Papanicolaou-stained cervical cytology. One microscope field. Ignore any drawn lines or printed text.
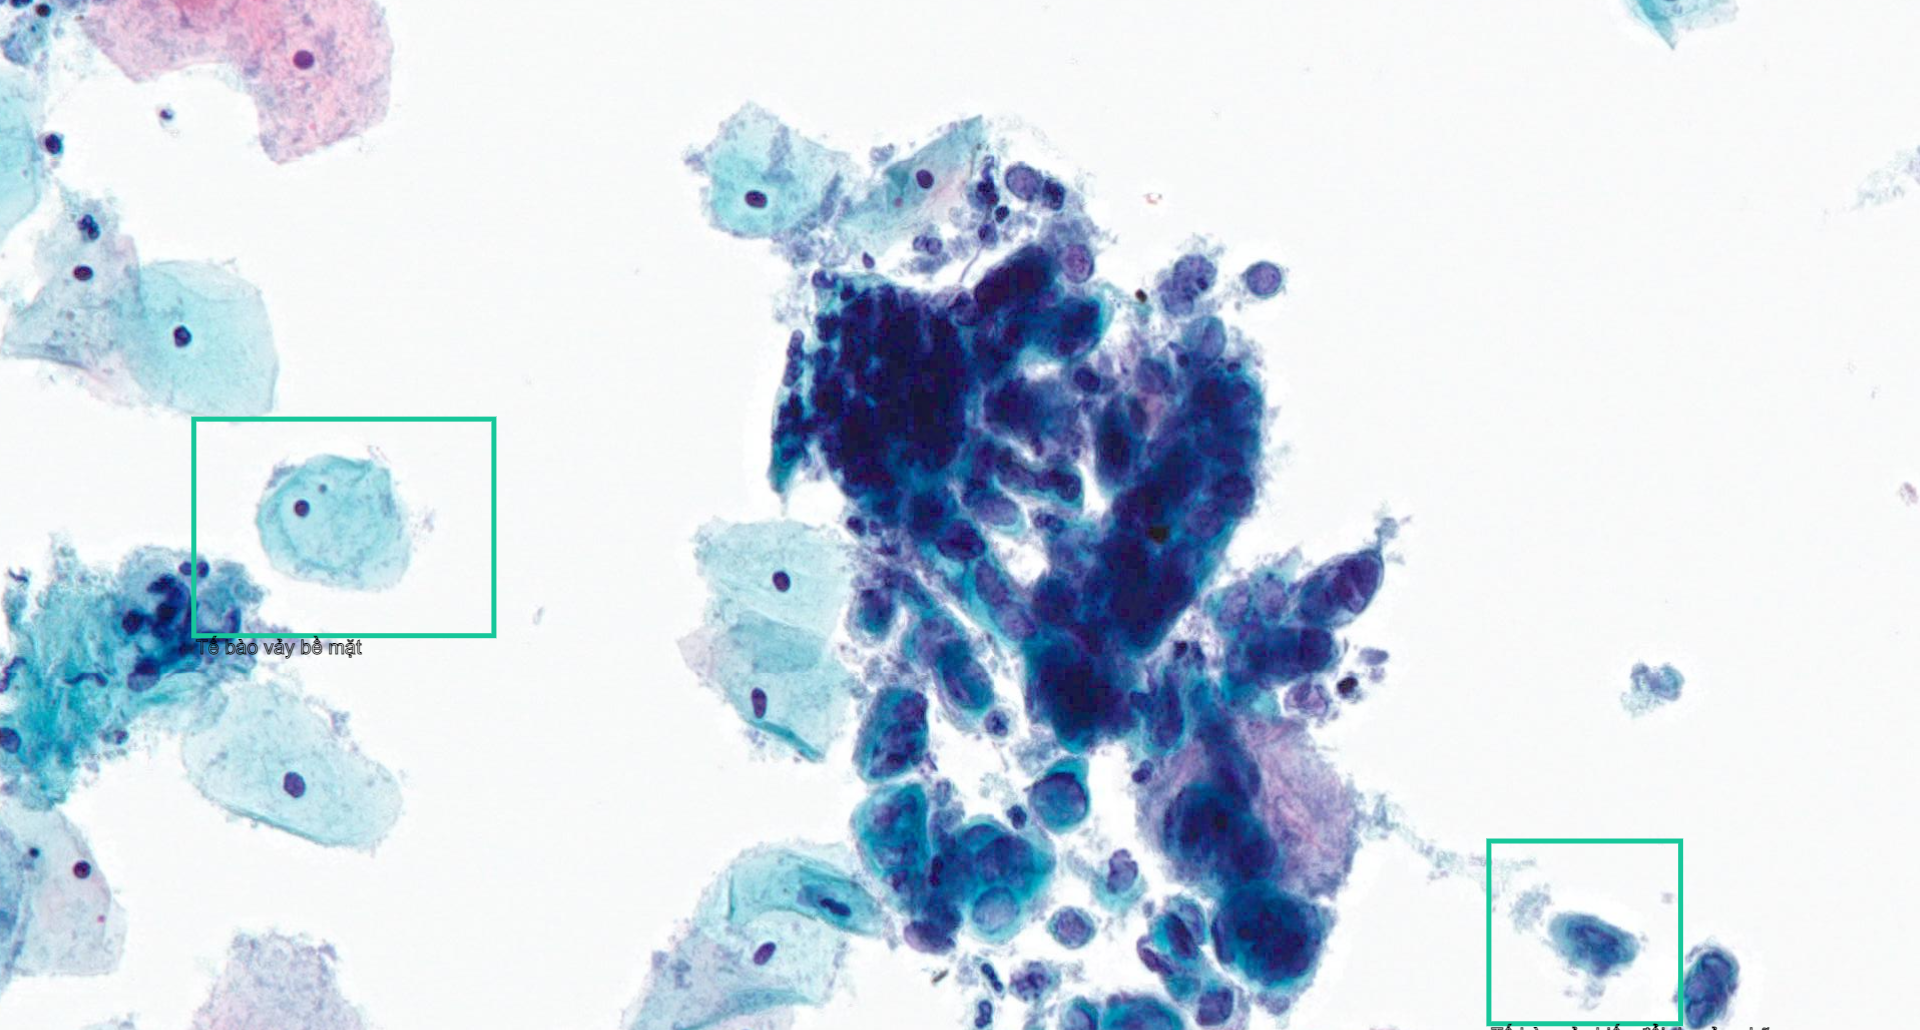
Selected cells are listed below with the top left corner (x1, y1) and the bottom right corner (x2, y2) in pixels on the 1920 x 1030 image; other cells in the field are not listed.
Superficial squamous cell(s) at x1=194, y1=419, x2=494, y2=636
Squamous cell(s) with repair at x1=584, y1=126, x2=1428, y2=1030